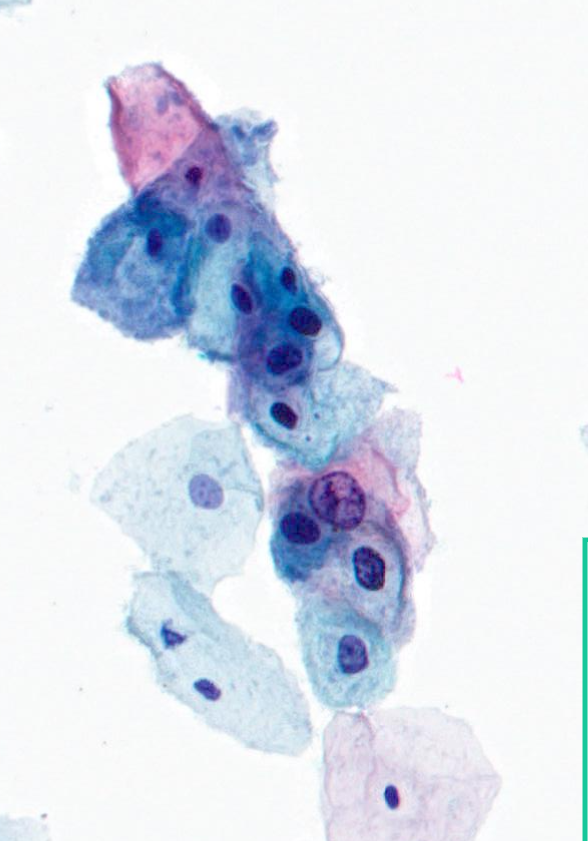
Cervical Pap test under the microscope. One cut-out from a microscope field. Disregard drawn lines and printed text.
Finding: LSIL
Category: epithelial cell abnormality, squamous